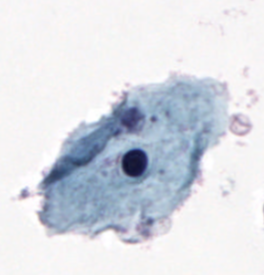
Cervical Pap test under the microscope.
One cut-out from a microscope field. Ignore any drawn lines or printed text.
Read as superficial squamous cell(s).